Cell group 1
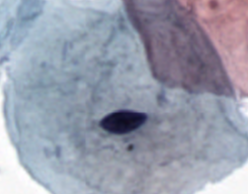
Gynecologic cytology (Pap test).
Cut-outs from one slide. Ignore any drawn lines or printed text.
Interpretation: superficial squamous cell(s).
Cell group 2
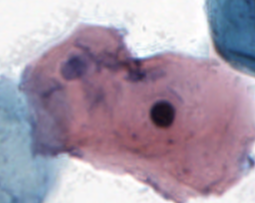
This shows superficial squamous cell(s).
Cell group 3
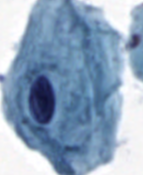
This shows superficial squamous cell(s).
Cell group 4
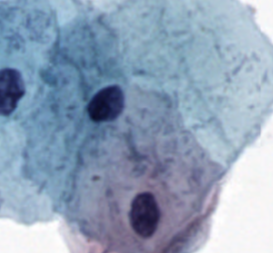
Read as superficial squamous cell(s).
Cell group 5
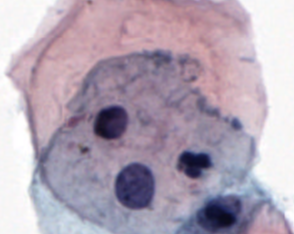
Read as superficial squamous cell(s).
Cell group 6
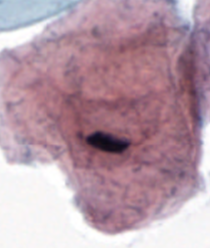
The finding here is superficial squamous cell(s).
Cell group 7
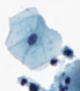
Intermediate squamous cell(s). Category: normal cellular component.
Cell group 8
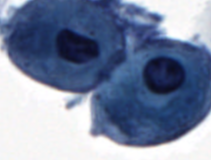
Squamous metaplasia. Category: non-neoplastic finding.